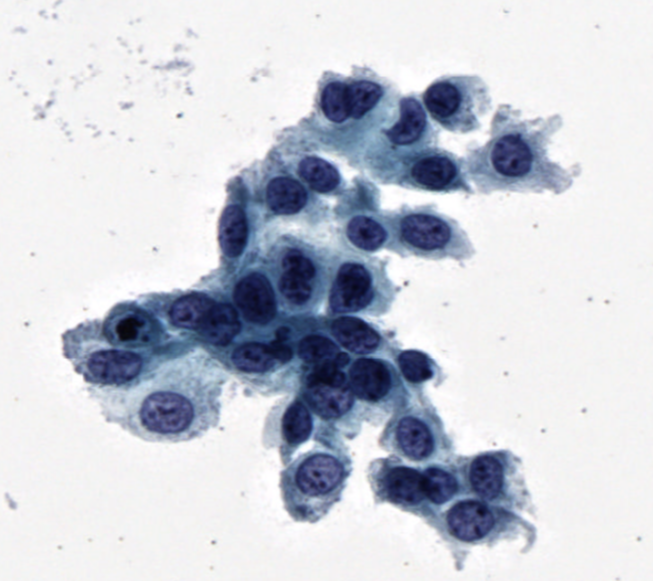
Cervical cytology, Papanicolaou stain.
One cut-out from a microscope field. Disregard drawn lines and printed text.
The finding here is HSIL.